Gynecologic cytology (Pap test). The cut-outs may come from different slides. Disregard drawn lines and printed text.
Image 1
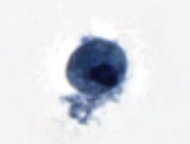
The finding here is parabasal cell(s).
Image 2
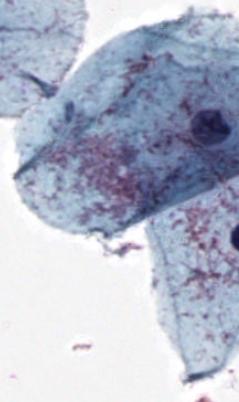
The finding here is intermediate squamous cell(s).
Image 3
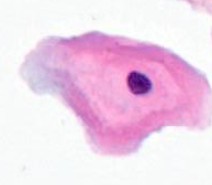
The finding here is superficial squamous cell(s).
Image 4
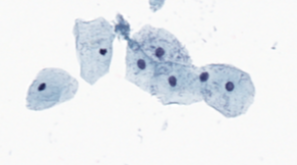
Intermediate squamous cell(s).
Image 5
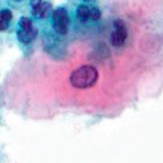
This shows superficial squamous cell(s).